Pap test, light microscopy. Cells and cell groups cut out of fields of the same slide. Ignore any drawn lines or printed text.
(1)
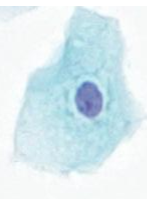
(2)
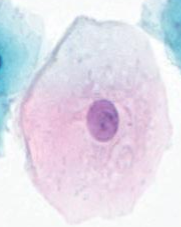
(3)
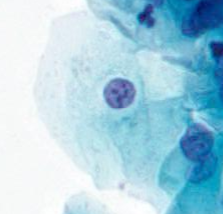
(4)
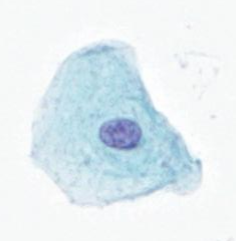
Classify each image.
Image 1: intermediate squamous cell(s)
Image 2: keratotic change
Image 3: intermediate squamous cell(s)
Image 4: intermediate squamous cell(s)